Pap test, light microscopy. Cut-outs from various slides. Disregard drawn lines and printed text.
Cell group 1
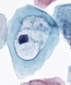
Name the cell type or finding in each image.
The finding here is low-grade squamous intraepithelial lesion (LSIL).
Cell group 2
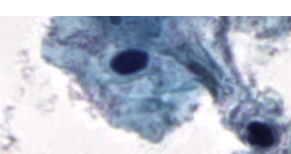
Seen here: superficial squamous cell(s) (category: normal cellular component).
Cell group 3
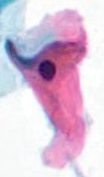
Superficial squamous cell(s).
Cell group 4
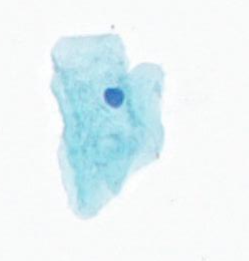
The finding here is intermediate squamous cell(s).
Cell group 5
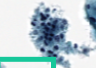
This shows neutrophil(s).
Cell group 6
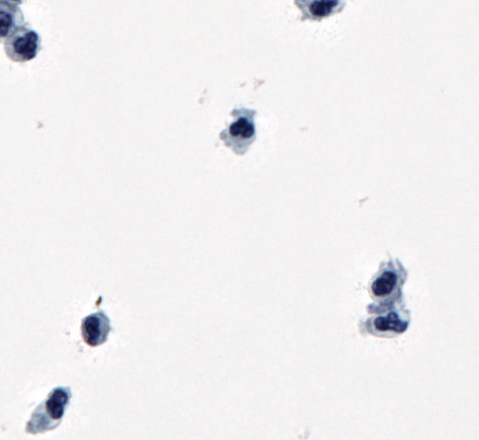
Neutrophil(s).
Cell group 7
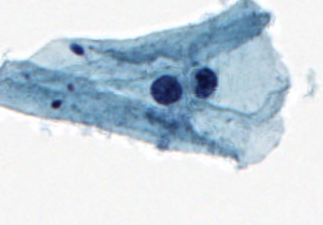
Interpretation: intermediate squamous cell(s).
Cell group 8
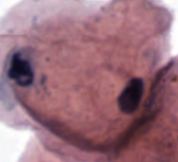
Superficial squamous cell(s).